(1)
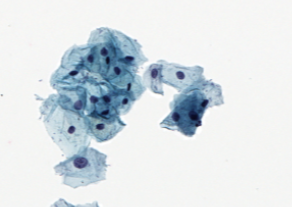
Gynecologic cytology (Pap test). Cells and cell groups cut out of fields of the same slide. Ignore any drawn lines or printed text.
Interpretation: intermediate squamous cell(s).
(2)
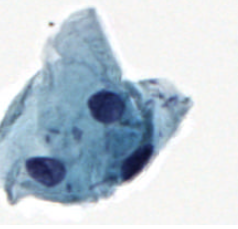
Read as intermediate squamous cell(s).
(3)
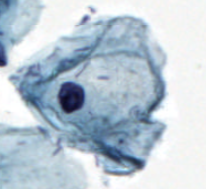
Intermediate squamous cell(s).
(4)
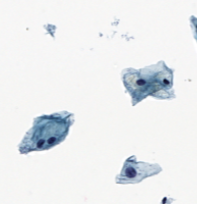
Intermediate squamous cell(s).
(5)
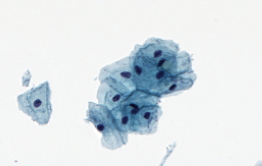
Seen here: intermediate squamous cell(s) (category: normal cellular component).
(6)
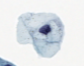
Intermediate squamous cell(s).